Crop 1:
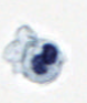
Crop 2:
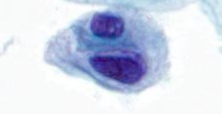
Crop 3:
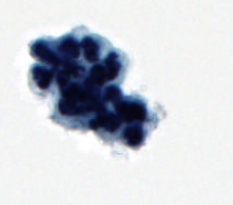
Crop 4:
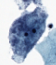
Gynecologic cytology (Pap test).
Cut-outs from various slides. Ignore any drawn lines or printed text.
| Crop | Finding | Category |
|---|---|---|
| 1 | polymorphonuclear neutrophil(s) | - |
| 2 | atypical squamous cells, cannot exclude HSIL (ASC-H) | epithelial cell abnormality, squamous |
| 3 | polymorphonuclear neutrophil(s) | - |
| 4 | shift in flora suggestive of bacterial vaginosis | organism |